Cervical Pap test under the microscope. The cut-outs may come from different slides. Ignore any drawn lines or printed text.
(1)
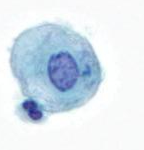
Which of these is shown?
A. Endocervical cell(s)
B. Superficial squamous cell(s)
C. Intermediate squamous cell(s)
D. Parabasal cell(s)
D. Parabasal cell(s)
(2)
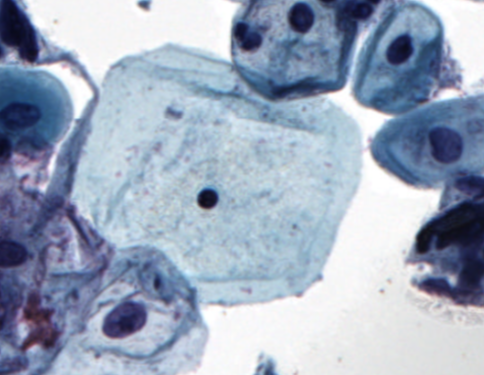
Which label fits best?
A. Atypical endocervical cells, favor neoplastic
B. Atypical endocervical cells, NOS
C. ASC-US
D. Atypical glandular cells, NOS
C. ASC-US